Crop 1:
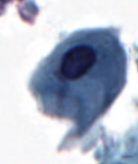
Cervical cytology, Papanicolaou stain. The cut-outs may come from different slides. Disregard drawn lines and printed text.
This shows squamous metaplasia.
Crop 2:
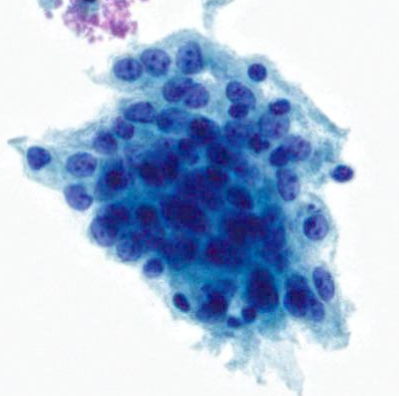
Atypical squamous cells, cannot exclude HSIL (ASC-H). Category: epithelial cell abnormality, squamous.
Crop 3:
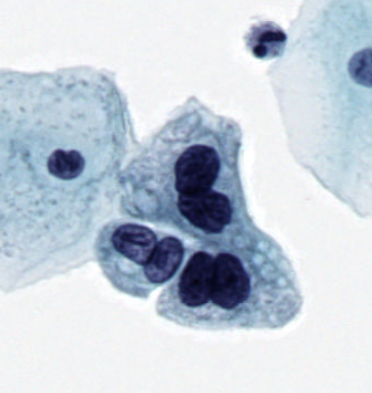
The finding here is atypical squamous cells, cannot exclude HSIL (ASC-H).